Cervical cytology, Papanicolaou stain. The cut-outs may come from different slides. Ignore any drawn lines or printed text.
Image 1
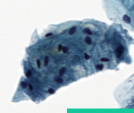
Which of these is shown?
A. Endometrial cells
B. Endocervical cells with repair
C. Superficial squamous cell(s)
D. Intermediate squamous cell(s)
D. Intermediate squamous cell(s)
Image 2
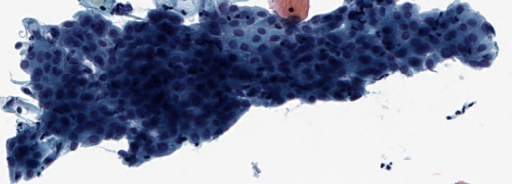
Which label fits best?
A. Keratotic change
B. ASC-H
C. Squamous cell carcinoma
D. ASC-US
B. ASC-H
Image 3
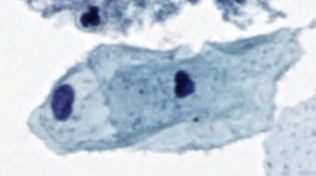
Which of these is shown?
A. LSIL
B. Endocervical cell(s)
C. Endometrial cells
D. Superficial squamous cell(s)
D. Superficial squamous cell(s)